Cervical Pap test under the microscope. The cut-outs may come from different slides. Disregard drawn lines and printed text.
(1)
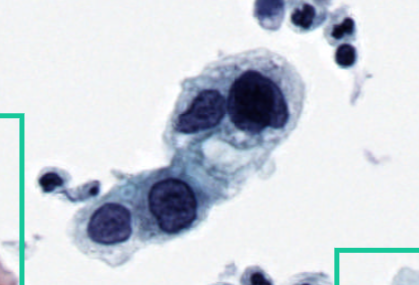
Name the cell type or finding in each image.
Seen here: high-grade squamous intraepithelial lesion (HSIL) (category: epithelial cell abnormality, squamous).
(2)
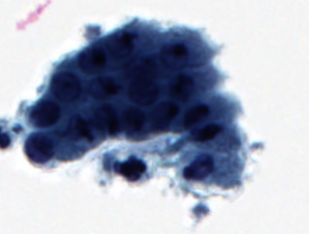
Endocervical cell(s). Category: normal cellular component.
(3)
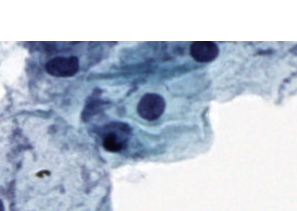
Read as intermediate squamous cell(s).
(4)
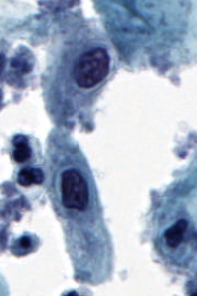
ASC-US.
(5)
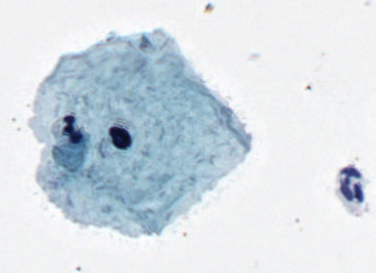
Interpretation: intermediate squamous cell(s).
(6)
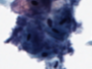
Shift in flora suggestive of bacterial vaginosis.
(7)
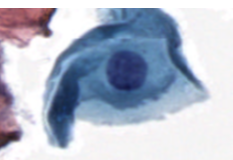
Read as squamous metaplasia.
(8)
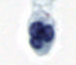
Interpretation: polymorphonuclear neutrophil(s).